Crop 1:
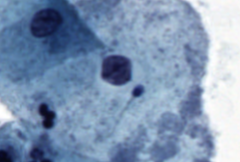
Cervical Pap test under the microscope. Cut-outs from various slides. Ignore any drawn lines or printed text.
Intermediate squamous cell(s). Category: normal cellular component.
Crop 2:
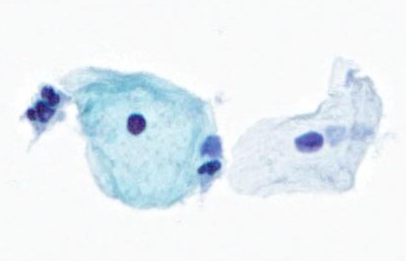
Seen here: intermediate squamous cell(s) (category: normal cellular component).
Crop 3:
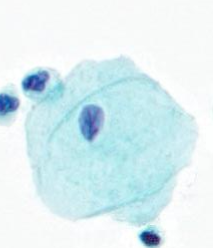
Interpretation: intermediate squamous cell(s).
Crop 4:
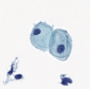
The finding here is parabasal cell(s).